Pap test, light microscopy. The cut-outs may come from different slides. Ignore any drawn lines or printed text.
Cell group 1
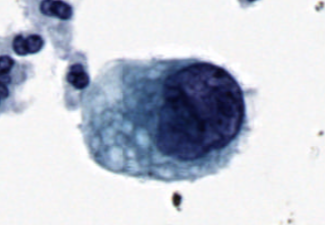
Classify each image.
Read as ASC-H.
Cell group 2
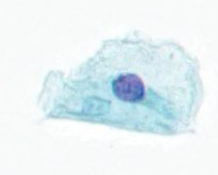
Read as intermediate squamous cell(s).
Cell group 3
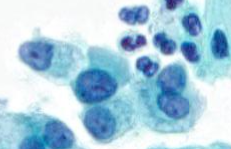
Seen here: endocervical glandular cell(s) (category: normal cellular component).
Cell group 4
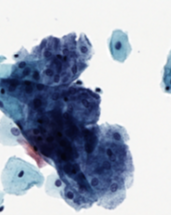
Interpretation: shift in flora suggestive of bacterial vaginosis.
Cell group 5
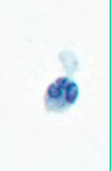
This shows polymorphonuclear neutrophil(s).